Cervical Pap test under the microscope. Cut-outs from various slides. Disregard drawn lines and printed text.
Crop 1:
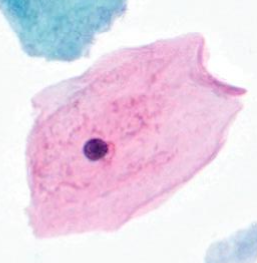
The finding here is superficial squamous cell(s).
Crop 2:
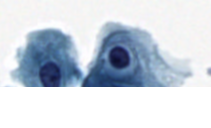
Seen here: squamous metaplasia (category: non-neoplastic finding).
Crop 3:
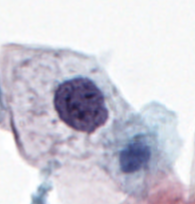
Read as squamous cell(s) with repair.
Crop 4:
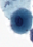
Interpretation: parabasal cell(s).
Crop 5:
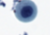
Seen here: squamous cell(s) with repair (category: non-neoplastic finding).
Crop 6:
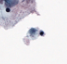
The finding here is Trichomonas vaginalis.
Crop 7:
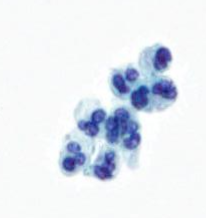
This shows neutrophil(s).
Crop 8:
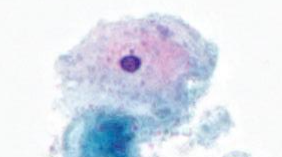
Interpretation: Trichomonas vaginalis.